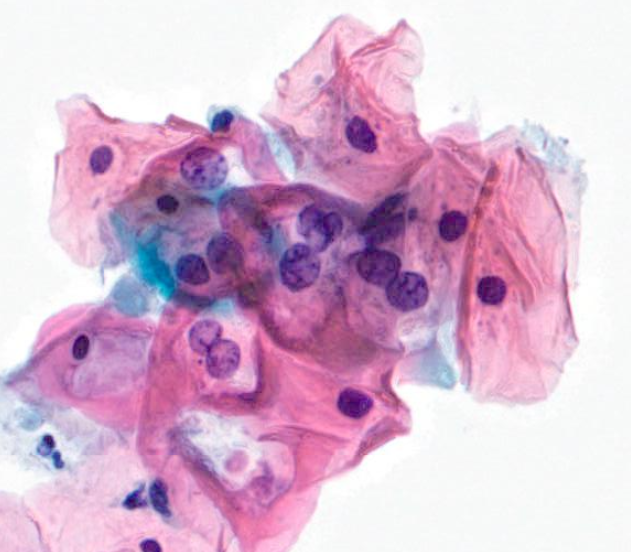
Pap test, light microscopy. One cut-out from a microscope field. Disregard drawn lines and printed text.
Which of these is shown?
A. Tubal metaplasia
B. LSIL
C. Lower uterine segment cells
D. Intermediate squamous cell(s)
B. LSIL